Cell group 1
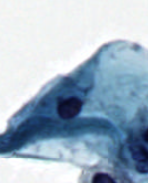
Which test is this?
Papanicolaou-stained cervical cytology.
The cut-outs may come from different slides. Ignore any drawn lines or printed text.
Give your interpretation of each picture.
Interpretation: superficial squamous cell(s).
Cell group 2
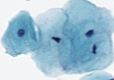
This shows intermediate squamous cell(s).
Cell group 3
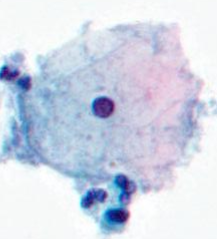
Interpretation: superficial squamous cell(s).
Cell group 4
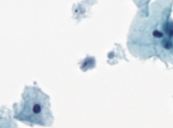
Trichomonas vaginalis.
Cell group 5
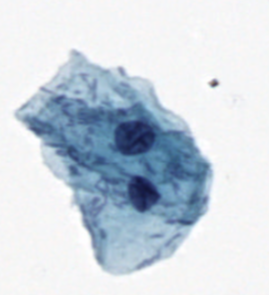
Interpretation: intermediate squamous cell(s).